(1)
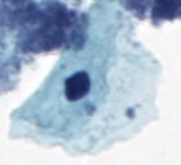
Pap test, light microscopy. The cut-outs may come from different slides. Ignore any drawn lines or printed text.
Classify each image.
Read as superficial squamous cell(s).
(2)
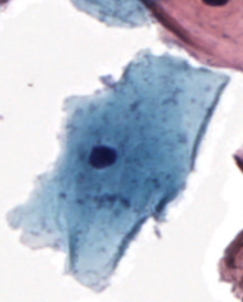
The finding here is superficial squamous cell(s).
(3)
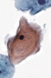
Seen here: superficial squamous cell(s) (category: normal cellular component).
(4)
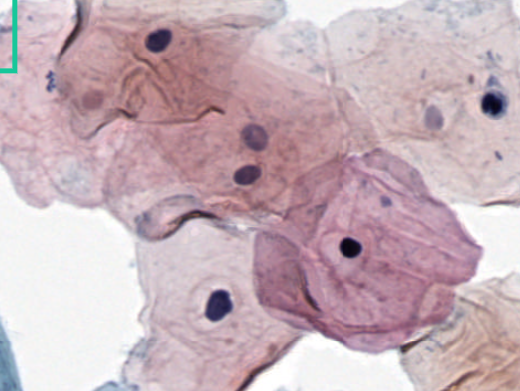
The finding here is superficial squamous cell(s).
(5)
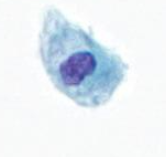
LSIL.
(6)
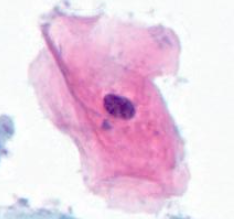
Superficial squamous cell(s). Category: normal cellular component.